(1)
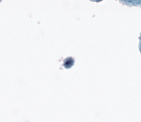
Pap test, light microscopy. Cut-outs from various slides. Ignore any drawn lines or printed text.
{"finding": "Trichomonas vaginalis", "category": "organism"}
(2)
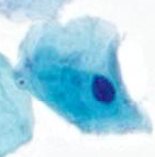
{"finding": "superficial squamous cell(s)", "category": "normal cellular component"}